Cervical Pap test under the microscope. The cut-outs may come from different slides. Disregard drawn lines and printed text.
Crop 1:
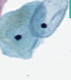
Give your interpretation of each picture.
Superficial squamous cell(s).
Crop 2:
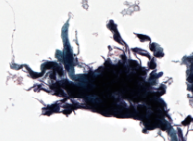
This shows HSIL.
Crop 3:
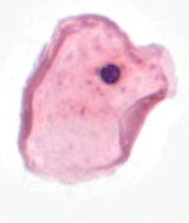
Read as superficial squamous cell(s).
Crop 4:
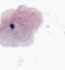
Read as superficial squamous cell(s).
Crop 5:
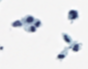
Read as endocervical glandular cell(s).
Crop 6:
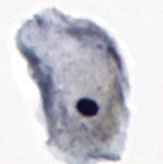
Seen here: superficial squamous cell(s) (category: normal cellular component).